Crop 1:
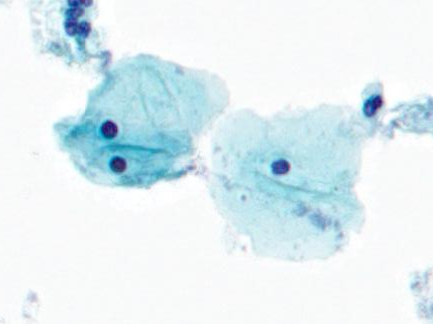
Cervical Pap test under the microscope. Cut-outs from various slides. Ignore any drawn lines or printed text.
{"finding": "superficial squamous cell(s)", "category": "normal cellular component"}
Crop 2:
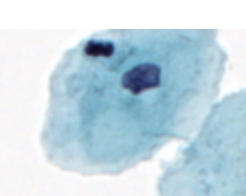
{"finding": "intermediate squamous cell(s)", "category": "normal cellular component"}
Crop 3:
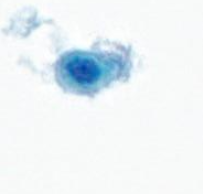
{"finding": "basal cell(s)", "category": "normal cellular component"}
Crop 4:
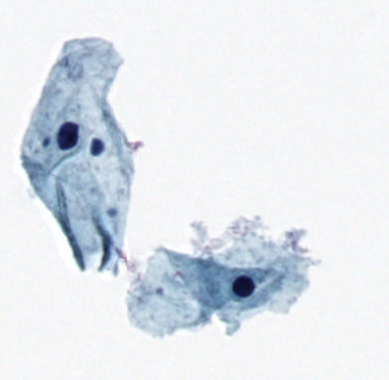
{"finding": "intermediate squamous cell(s)", "category": "normal cellular component"}
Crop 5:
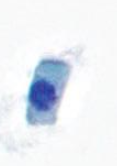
{"finding": "endocervical cell(s)", "category": "normal cellular component"}
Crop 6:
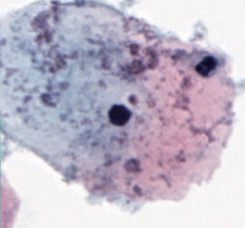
{"finding": "superficial squamous cell(s)", "category": "normal cellular component"}
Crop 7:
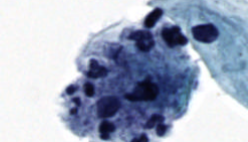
{"finding": "neutrophil(s)"}
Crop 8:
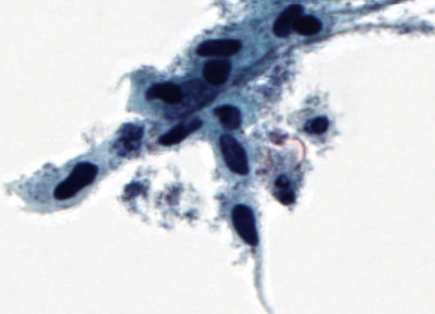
{"finding": "squamous cell carcinoma", "category": "epithelial cell abnormality, squamous"}